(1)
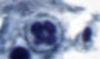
Cervical Pap test under the microscope.
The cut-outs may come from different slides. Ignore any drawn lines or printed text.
Finding: neutrophil(s)
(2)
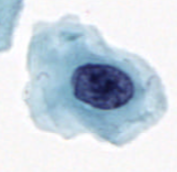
Finding: ASC-US
Category: epithelial cell abnormality, squamous
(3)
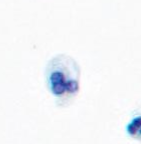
Finding: neutrophil(s)